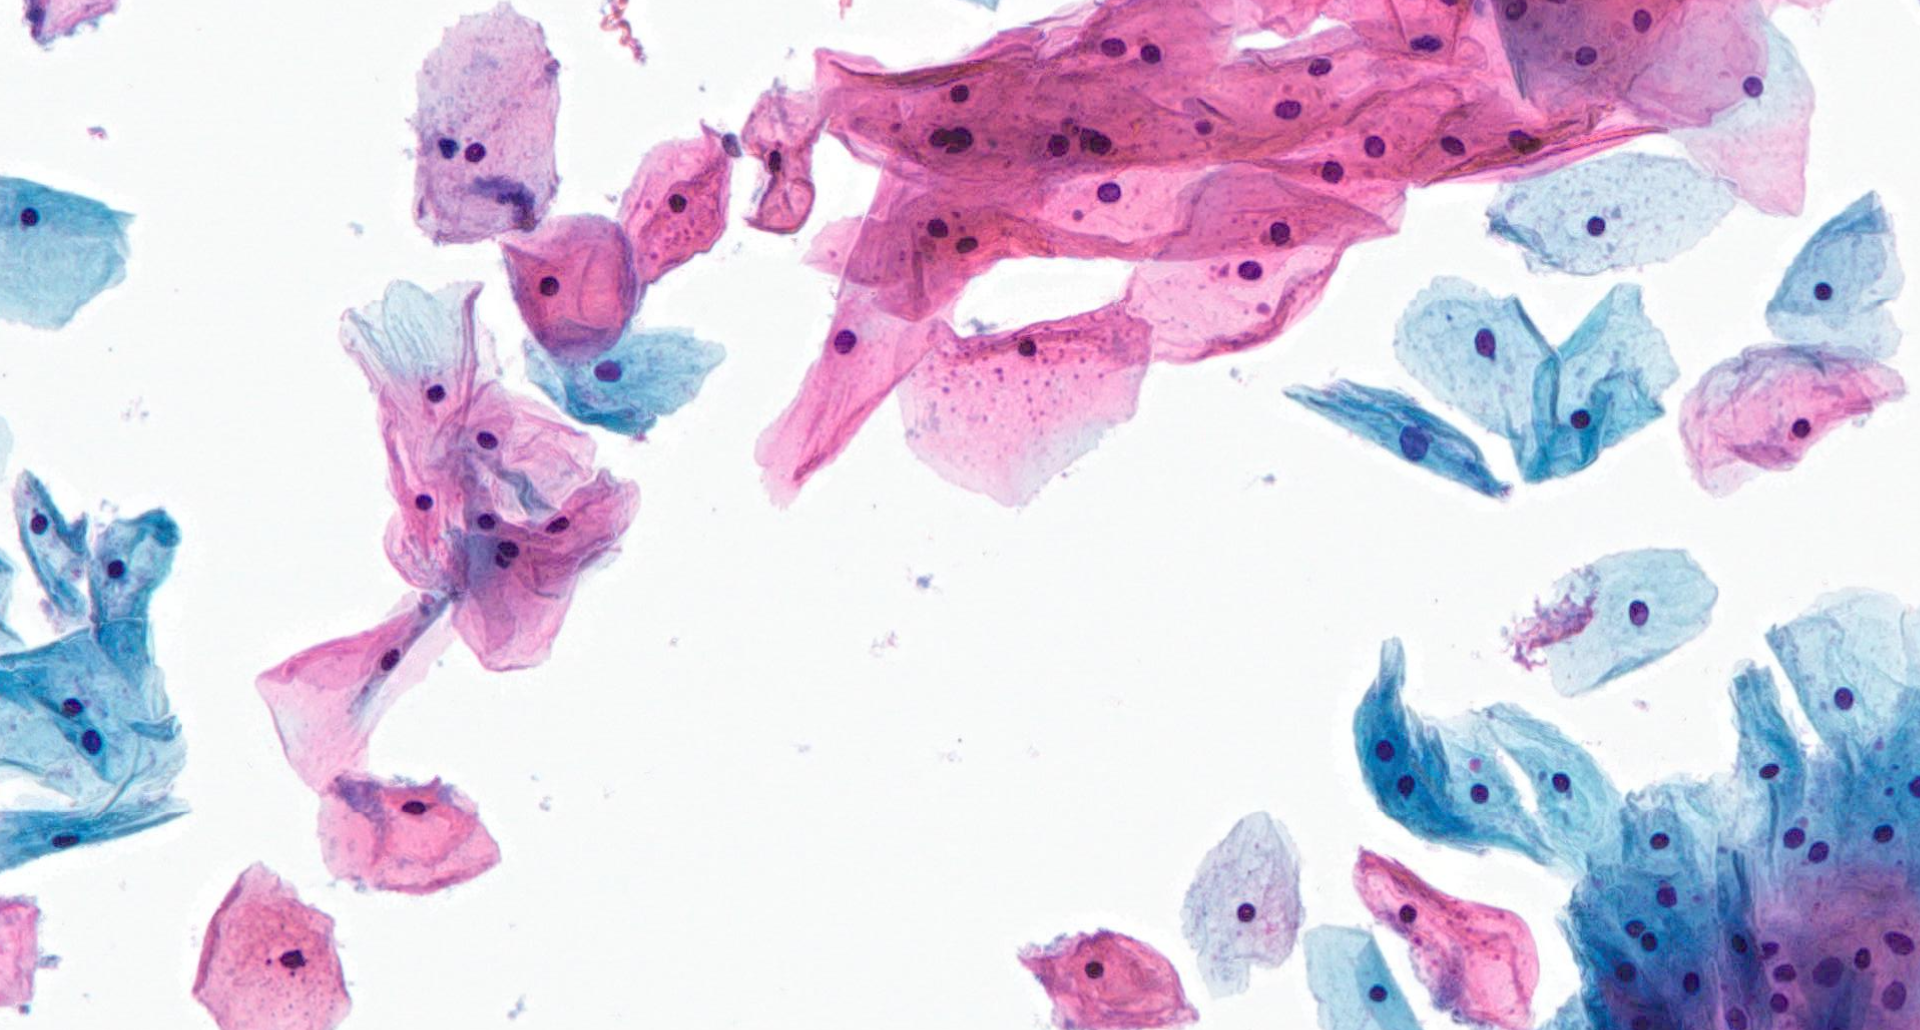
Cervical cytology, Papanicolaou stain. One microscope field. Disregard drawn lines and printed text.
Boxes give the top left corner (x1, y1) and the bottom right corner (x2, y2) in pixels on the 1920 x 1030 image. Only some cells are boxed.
Shift in flora suggestive of bacterial vaginosis at x1=299, y1=754, x2=549, y2=916
Superficial squamous cell(s) at x1=884, y1=300, x2=1170, y2=533
Intermediate squamous cell(s) at x1=1269, y1=345, x2=1516, y2=549
Superficial squamous cell(s) at x1=1485, y1=147, x2=1762, y2=292
Superficial squamous cell(s) at x1=1671, y1=313, x2=1918, y2=514